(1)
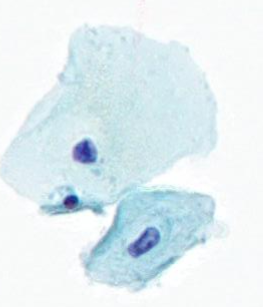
Cervical cytology, Papanicolaou stain.
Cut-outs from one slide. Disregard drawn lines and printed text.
Finding: intermediate squamous cell(s)
Category: normal cellular component
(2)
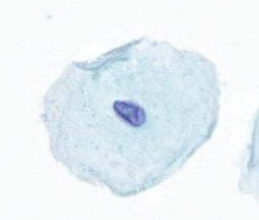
Finding: intermediate squamous cell(s)
Category: normal cellular component
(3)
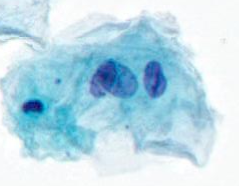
Finding: intermediate squamous cell(s)
Category: normal cellular component
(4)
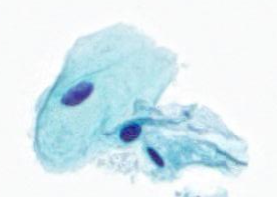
Finding: intermediate squamous cell(s)
Category: normal cellular component
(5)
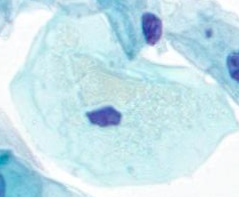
Finding: intermediate squamous cell(s)
Category: normal cellular component